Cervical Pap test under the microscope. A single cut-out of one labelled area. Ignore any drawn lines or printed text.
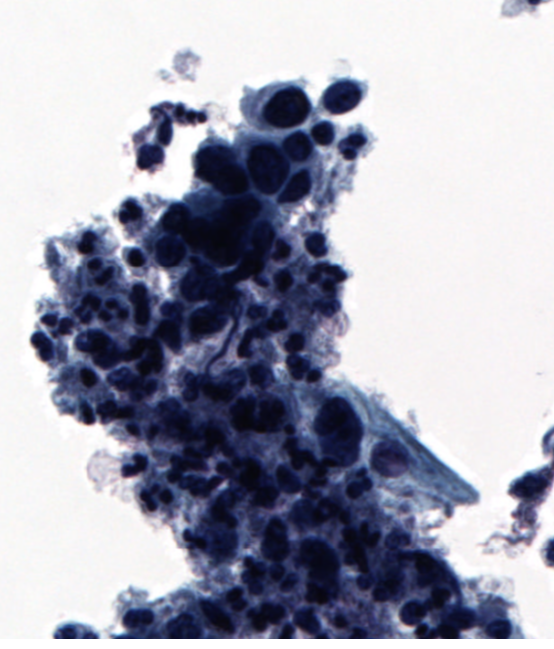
Squamous cell carcinoma (SCC). Category: epithelial cell abnormality, squamous.